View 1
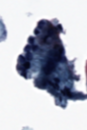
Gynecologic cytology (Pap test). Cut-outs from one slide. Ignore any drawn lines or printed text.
This shows endocervical glandular cell(s).
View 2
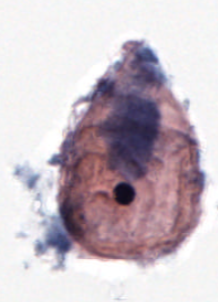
Superficial squamous cell(s).
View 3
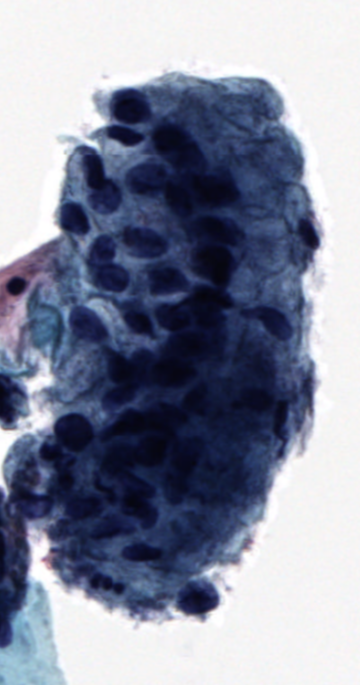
Seen here: endocervical glandular cell(s) (category: normal cellular component).
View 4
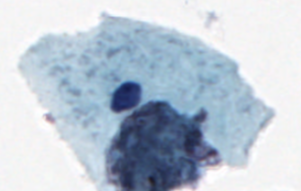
Superficial squamous cell(s).
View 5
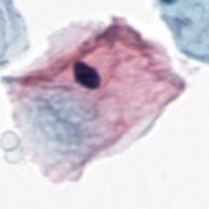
Superficial squamous cell(s).
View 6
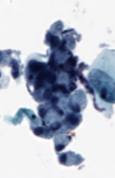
Seen here: endocervical glandular cell(s) (category: normal cellular component).